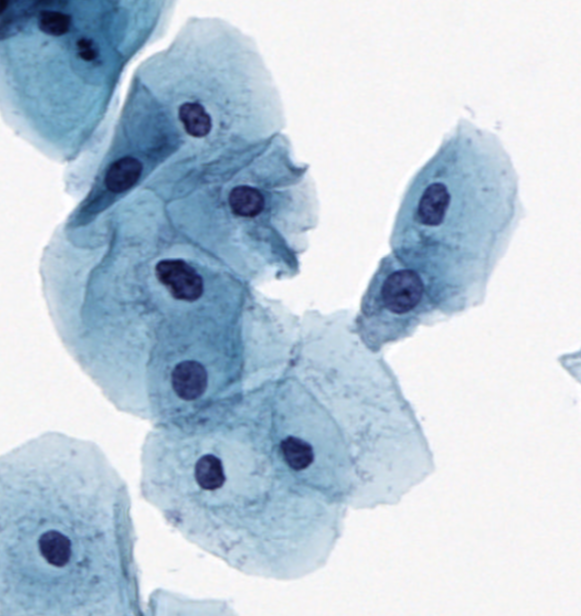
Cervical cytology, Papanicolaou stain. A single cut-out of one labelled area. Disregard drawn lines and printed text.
Intermediate squamous cell(s). Category: normal cellular component.